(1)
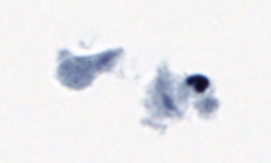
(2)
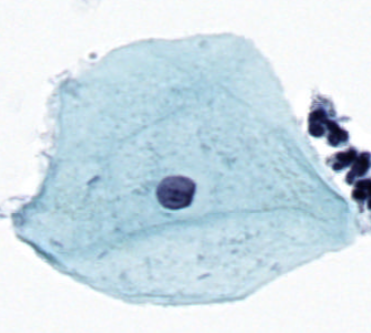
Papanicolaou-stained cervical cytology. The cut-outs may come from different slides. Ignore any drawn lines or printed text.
Image 1: Trichomonas vaginalis
Image 2: intermediate squamous cell(s)